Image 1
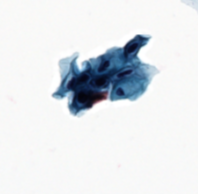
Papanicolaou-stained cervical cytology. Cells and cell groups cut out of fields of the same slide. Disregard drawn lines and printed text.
LSIL. Category: epithelial cell abnormality, squamous.
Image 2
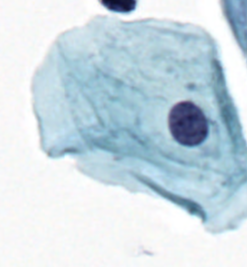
Intermediate squamous cell(s).